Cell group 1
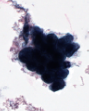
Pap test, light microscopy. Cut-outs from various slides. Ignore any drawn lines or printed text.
Interpretation: endocervical glandular cell(s).
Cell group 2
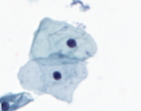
Intermediate squamous cell(s).